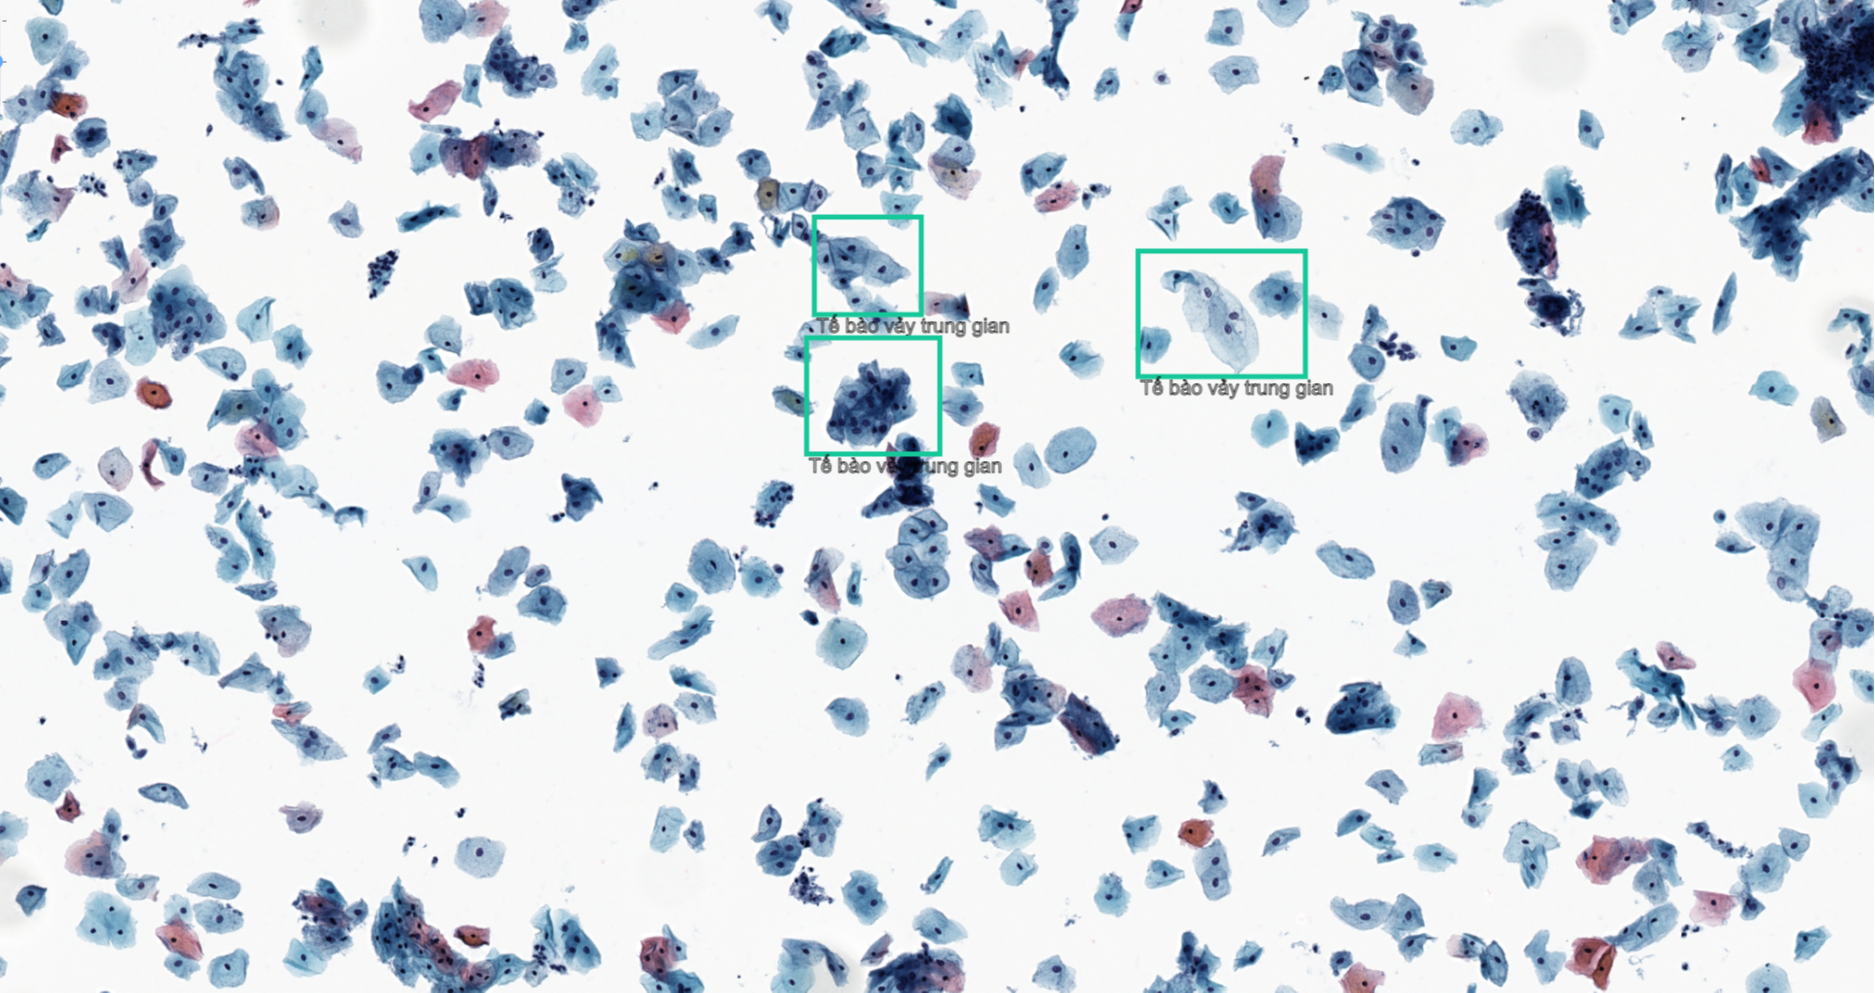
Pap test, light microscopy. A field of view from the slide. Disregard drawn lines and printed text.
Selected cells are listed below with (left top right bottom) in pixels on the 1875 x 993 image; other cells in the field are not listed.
- (728 794 864 908): intermediate squamous cell(s)
- (807 338 940 455): intermediate squamous cell(s)
- (1024 405 1108 495): superficial squamous cell(s)
- (1139 252 1306 377): intermediate squamous cell(s)
- (1503 465 1659 595): superficial squamous cell(s)